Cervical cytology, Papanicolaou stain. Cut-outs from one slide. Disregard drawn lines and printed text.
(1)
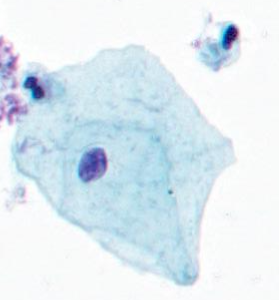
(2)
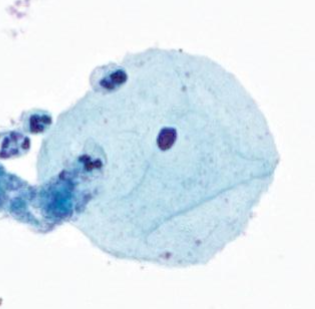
Image 1: intermediate squamous cell(s)
Image 2: superficial squamous cell(s)